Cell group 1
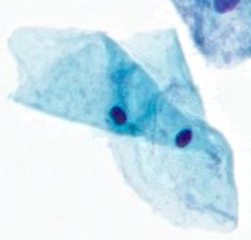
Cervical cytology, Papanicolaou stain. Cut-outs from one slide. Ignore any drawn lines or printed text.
{"finding": "intermediate squamous cell(s)", "category": "normal cellular component"}
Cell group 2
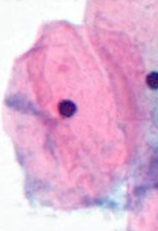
{"finding": "superficial squamous cell(s)", "category": "normal cellular component"}
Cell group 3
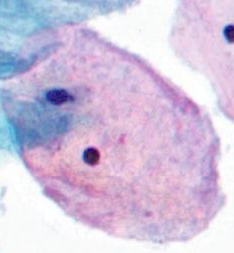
{"finding": "superficial squamous cell(s)", "category": "normal cellular component"}
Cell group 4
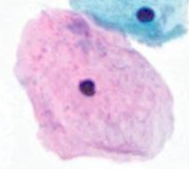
{"finding": "superficial squamous cell(s)", "category": "normal cellular component"}
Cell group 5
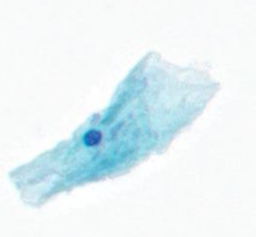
{"finding": "intermediate squamous cell(s)", "category": "normal cellular component"}